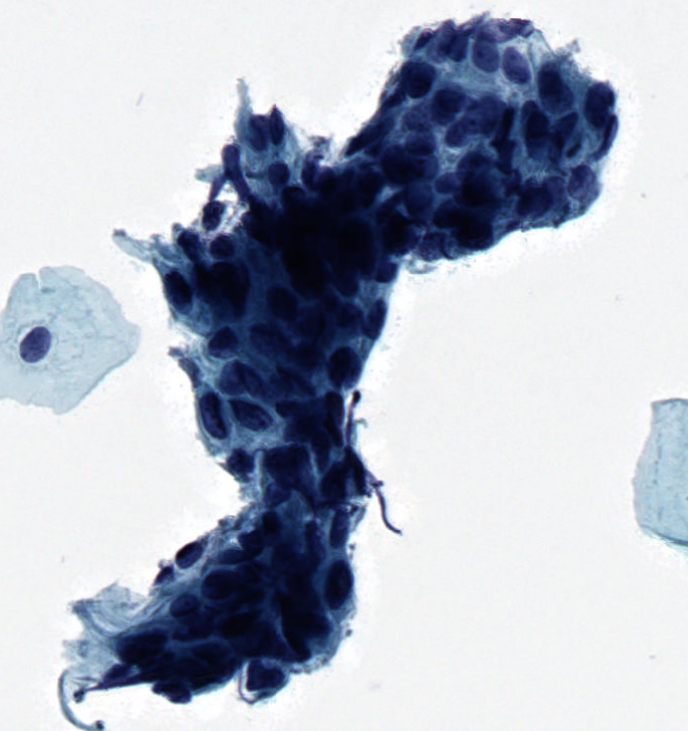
Gynecologic cytology (Pap test).
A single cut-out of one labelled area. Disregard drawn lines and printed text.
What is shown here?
Seen here: endocervical glandular cell(s) (category: normal cellular component).